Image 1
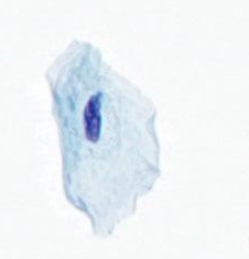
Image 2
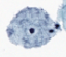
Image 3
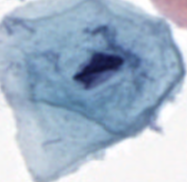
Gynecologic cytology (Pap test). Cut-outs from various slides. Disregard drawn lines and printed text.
Image 1: intermediate squamous cell(s)
Image 2: Gardnerella vaginalis
Image 3: superficial squamous cell(s)